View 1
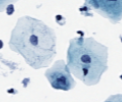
Gynecologic cytology (Pap test).
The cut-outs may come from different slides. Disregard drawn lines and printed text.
Intermediate squamous cell(s).
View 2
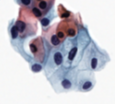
Interpretation: LSIL.
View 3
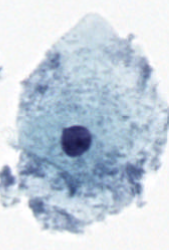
Intermediate squamous cell(s).
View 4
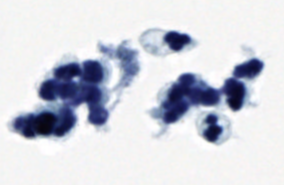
The finding here is neutrophil(s).
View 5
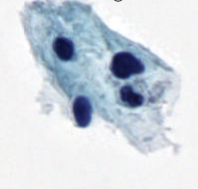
Intermediate squamous cell(s). Category: normal cellular component.
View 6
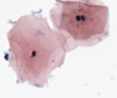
Superficial squamous cell(s). Category: normal cellular component.